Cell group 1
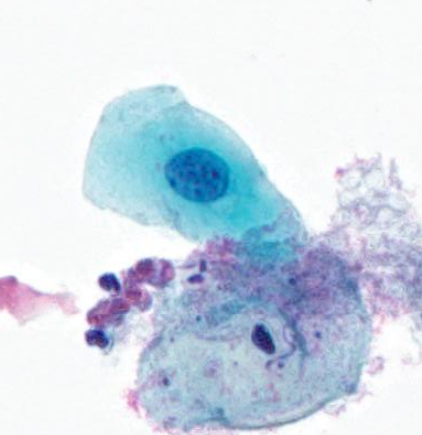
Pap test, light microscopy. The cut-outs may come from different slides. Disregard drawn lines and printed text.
Finding: squamous metaplasia
Category: non-neoplastic finding
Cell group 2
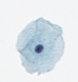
Finding: intermediate squamous cell(s)
Category: normal cellular component